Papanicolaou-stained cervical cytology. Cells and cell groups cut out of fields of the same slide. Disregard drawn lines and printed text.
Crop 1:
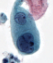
Cell(s) infected with herpes simplex virus (HSV). Category: organism.
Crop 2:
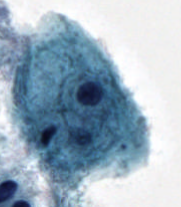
Seen here: intermediate squamous cell(s) (category: normal cellular component).
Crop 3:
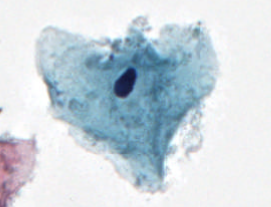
Superficial squamous cell(s). Category: normal cellular component.
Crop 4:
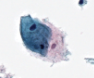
Superficial squamous cell(s). Category: normal cellular component.
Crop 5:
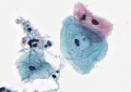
Superficial squamous cell(s).
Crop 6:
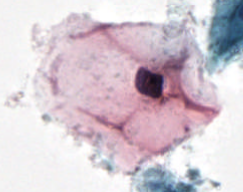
The finding here is superficial squamous cell(s).
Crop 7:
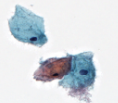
Superficial squamous cell(s). Category: normal cellular component.
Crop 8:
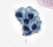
Read as endocervical cell(s).